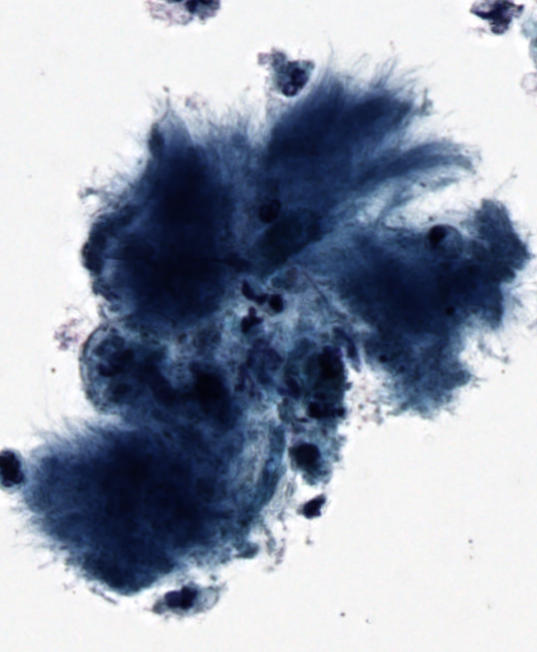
Cervical Pap test under the microscope.
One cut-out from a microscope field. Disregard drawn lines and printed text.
Bacteria morphologically consistent with Actinomyces spp.